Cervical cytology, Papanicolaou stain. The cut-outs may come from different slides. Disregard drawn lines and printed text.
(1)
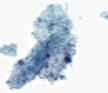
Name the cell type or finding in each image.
Gardnerella vaginalis.
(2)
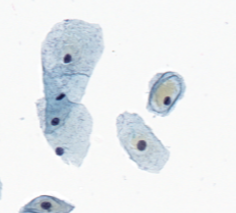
Read as intermediate squamous cell(s).
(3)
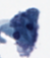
Interpretation: Gardnerella vaginalis.
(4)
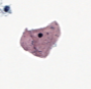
The finding here is superficial squamous cell(s).